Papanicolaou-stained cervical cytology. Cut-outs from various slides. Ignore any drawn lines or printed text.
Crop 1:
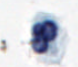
This shows neutrophil(s).
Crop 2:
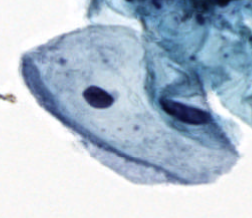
Seen here: superficial squamous cell(s) (category: normal cellular component).
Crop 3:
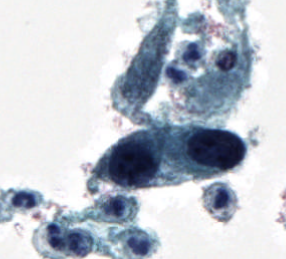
The finding here is high-grade squamous intraepithelial lesion (HSIL).
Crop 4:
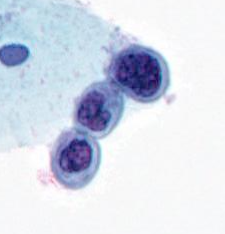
The finding here is cellular changes consistent with herpes simplex virus.
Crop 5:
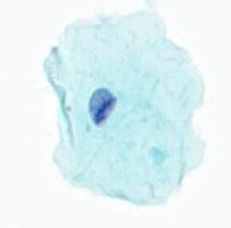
Seen here: intermediate squamous cell(s) (category: normal cellular component).
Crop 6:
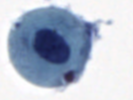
Parabasal cell(s). Category: normal cellular component.
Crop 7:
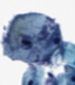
This shows Gardnerella vaginalis.
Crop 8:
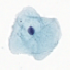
Superficial squamous cell(s). Category: normal cellular component.